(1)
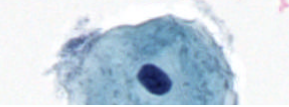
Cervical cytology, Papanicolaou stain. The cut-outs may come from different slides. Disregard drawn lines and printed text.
Seen here: intermediate squamous cell(s) (category: normal cellular component).
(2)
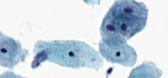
Interpretation: intermediate squamous cell(s).
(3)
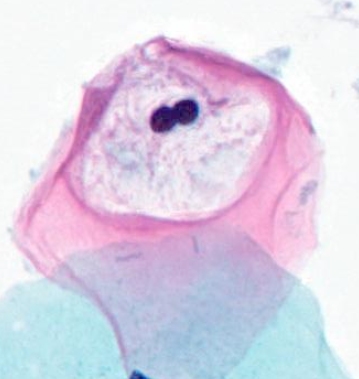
Atypical squamous cells of undetermined significance (ASC-US). Category: epithelial cell abnormality, squamous.
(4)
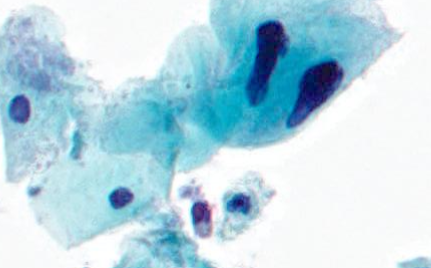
Interpretation: LSIL.